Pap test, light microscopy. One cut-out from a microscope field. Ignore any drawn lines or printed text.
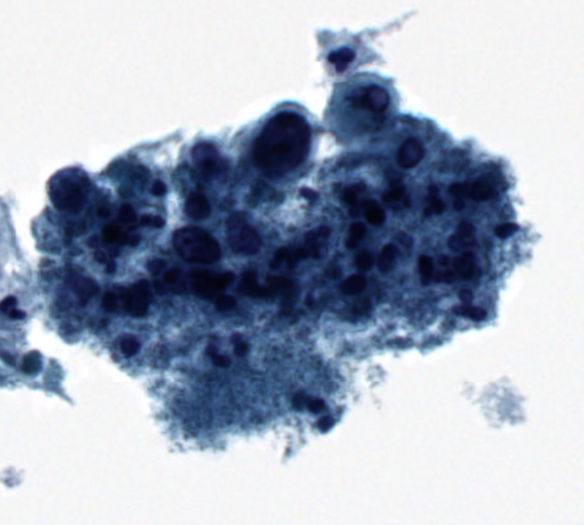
Finding: high-grade squamous intraepithelial lesion (HSIL)
Category: epithelial cell abnormality, squamous